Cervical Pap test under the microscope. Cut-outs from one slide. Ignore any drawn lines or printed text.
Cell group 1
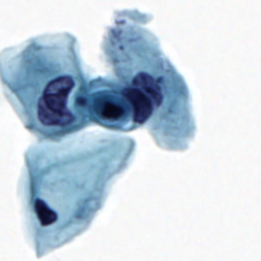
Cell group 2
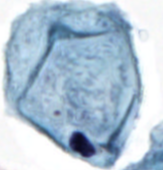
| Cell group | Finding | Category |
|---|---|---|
| 1 | intermediate squamous cell(s) | normal cellular component |
| 2 | superficial squamous cell(s) | normal cellular component |